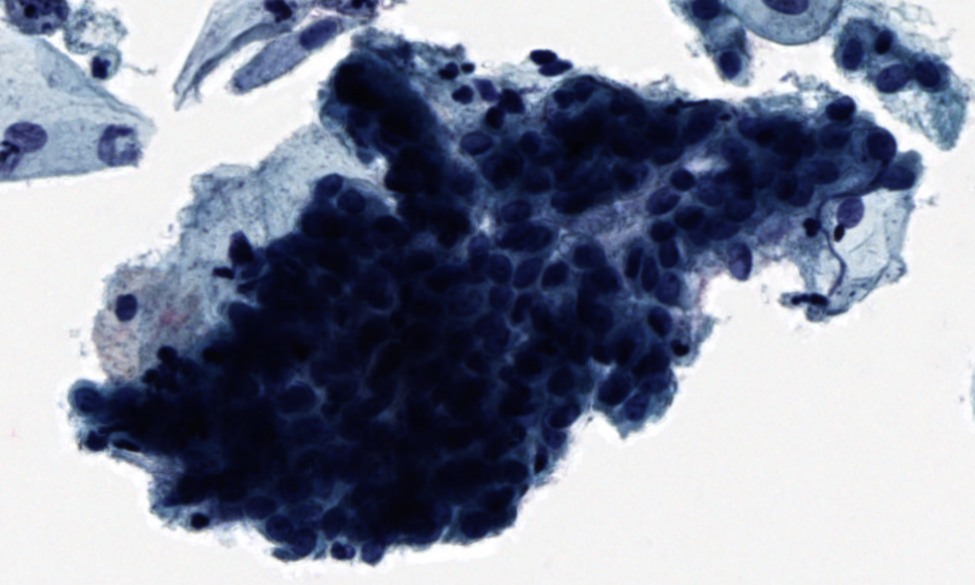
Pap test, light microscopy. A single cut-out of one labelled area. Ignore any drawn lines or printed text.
Finding: parabasal cell(s)
Category: normal cellular component